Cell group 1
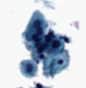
Cervical cytology, Papanicolaou stain.
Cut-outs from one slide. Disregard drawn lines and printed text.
Finding: squamous metaplasia
Category: non-neoplastic finding
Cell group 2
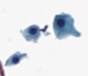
Finding: squamous metaplasia
Category: non-neoplastic finding
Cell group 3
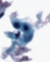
Finding: squamous metaplasia
Category: non-neoplastic finding
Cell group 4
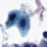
Finding: squamous metaplasia
Category: non-neoplastic finding
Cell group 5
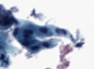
Finding: squamous metaplasia
Category: non-neoplastic finding